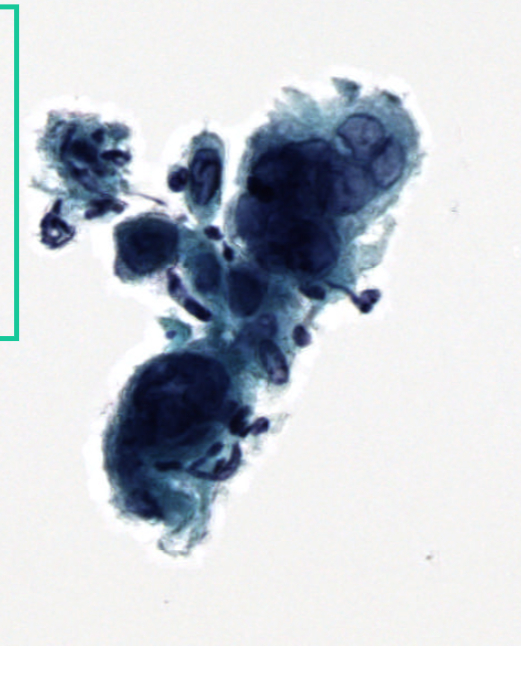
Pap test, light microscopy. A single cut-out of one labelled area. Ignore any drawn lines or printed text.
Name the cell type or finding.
The finding here is HSV-infected cell(s).